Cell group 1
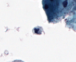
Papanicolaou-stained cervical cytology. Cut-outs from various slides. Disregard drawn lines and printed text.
Finding: Trichomonas vaginalis
Category: organism
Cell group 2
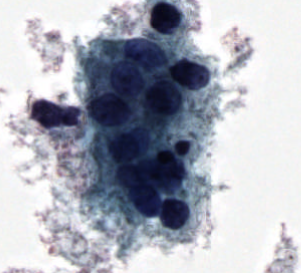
Finding: high-grade squamous intraepithelial lesion (HSIL)
Category: epithelial cell abnormality, squamous